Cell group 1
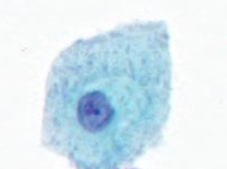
Pap test, light microscopy.
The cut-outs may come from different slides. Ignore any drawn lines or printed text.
Finding: Gardnerella vaginalis (shift in flora suggestive of bacterial vaginosis)
Category: organism
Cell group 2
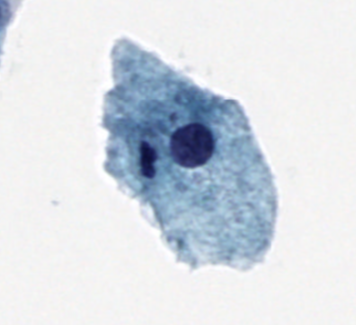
Finding: Gardnerella vaginalis (shift in flora suggestive of bacterial vaginosis)
Category: organism
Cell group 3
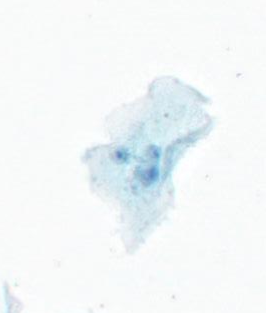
Finding: Trichomonas vaginalis
Category: organism
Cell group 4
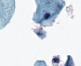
Finding: Trichomonas vaginalis
Category: organism
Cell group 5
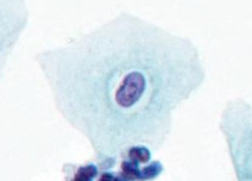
Finding: intermediate squamous cell(s)
Category: normal cellular component